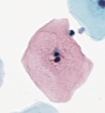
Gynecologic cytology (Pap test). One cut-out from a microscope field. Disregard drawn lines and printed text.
Superficial squamous cell(s). Category: normal cellular component.